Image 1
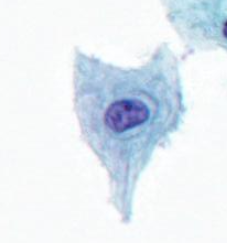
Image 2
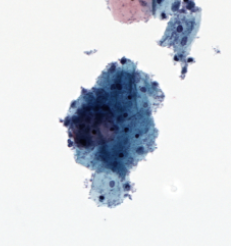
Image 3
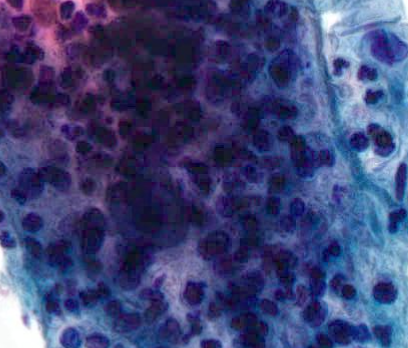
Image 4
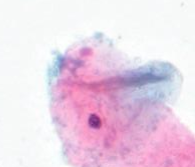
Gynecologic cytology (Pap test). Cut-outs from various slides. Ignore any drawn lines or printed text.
Image 1: low-grade squamous intraepithelial lesion (LSIL)
Image 2: Gardnerella vaginalis
Image 3: polymorphonuclear neutrophil(s)
Image 4: superficial squamous cell(s)